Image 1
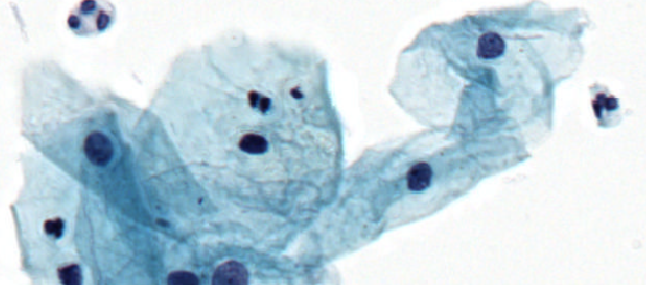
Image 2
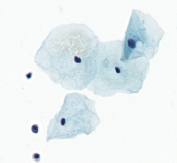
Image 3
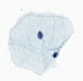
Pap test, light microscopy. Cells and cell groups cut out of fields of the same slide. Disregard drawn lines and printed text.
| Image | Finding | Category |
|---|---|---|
| 1 | intermediate squamous cell(s) | normal cellular component |
| 2 | superficial squamous cell(s) | normal cellular component |
| 3 | superficial squamous cell(s) | normal cellular component |